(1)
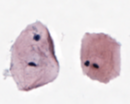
Papanicolaou-stained cervical cytology.
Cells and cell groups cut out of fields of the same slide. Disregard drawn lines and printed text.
Seen here: superficial squamous cell(s) (category: normal cellular component).
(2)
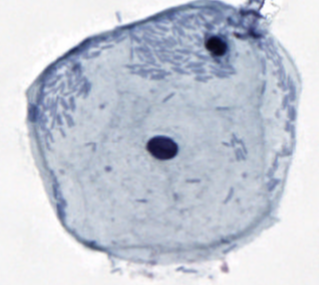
The finding here is intermediate squamous cell(s).
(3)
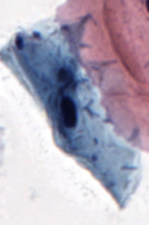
Seen here: intermediate squamous cell(s) (category: normal cellular component).
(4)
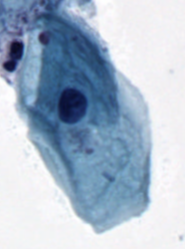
This shows intermediate squamous cell(s).